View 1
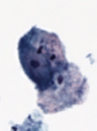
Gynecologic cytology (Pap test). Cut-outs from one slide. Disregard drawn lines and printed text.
This shows Gardnerella vaginalis.
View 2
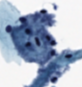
The finding here is Gardnerella vaginalis.
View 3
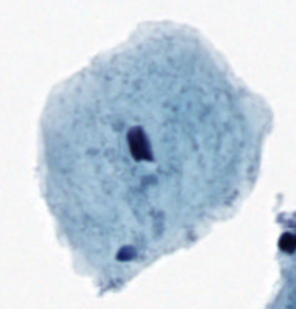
Interpretation: intermediate squamous cell(s).
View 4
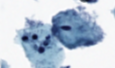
Seen here: Gardnerella vaginalis (category: organism).
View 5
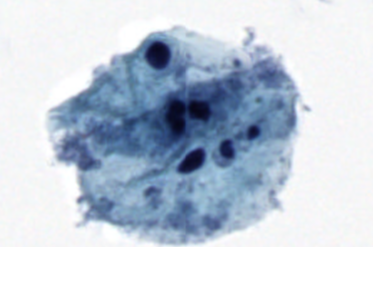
Read as Gardnerella vaginalis.
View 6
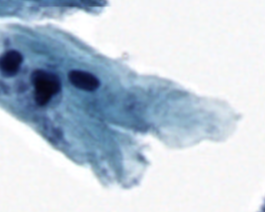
Interpretation: superficial squamous cell(s).
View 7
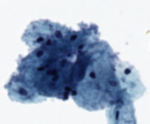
Gardnerella vaginalis.
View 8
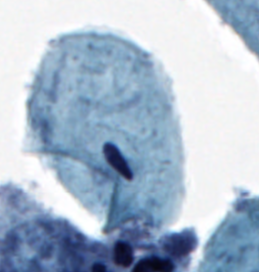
Read as superficial squamous cell(s).